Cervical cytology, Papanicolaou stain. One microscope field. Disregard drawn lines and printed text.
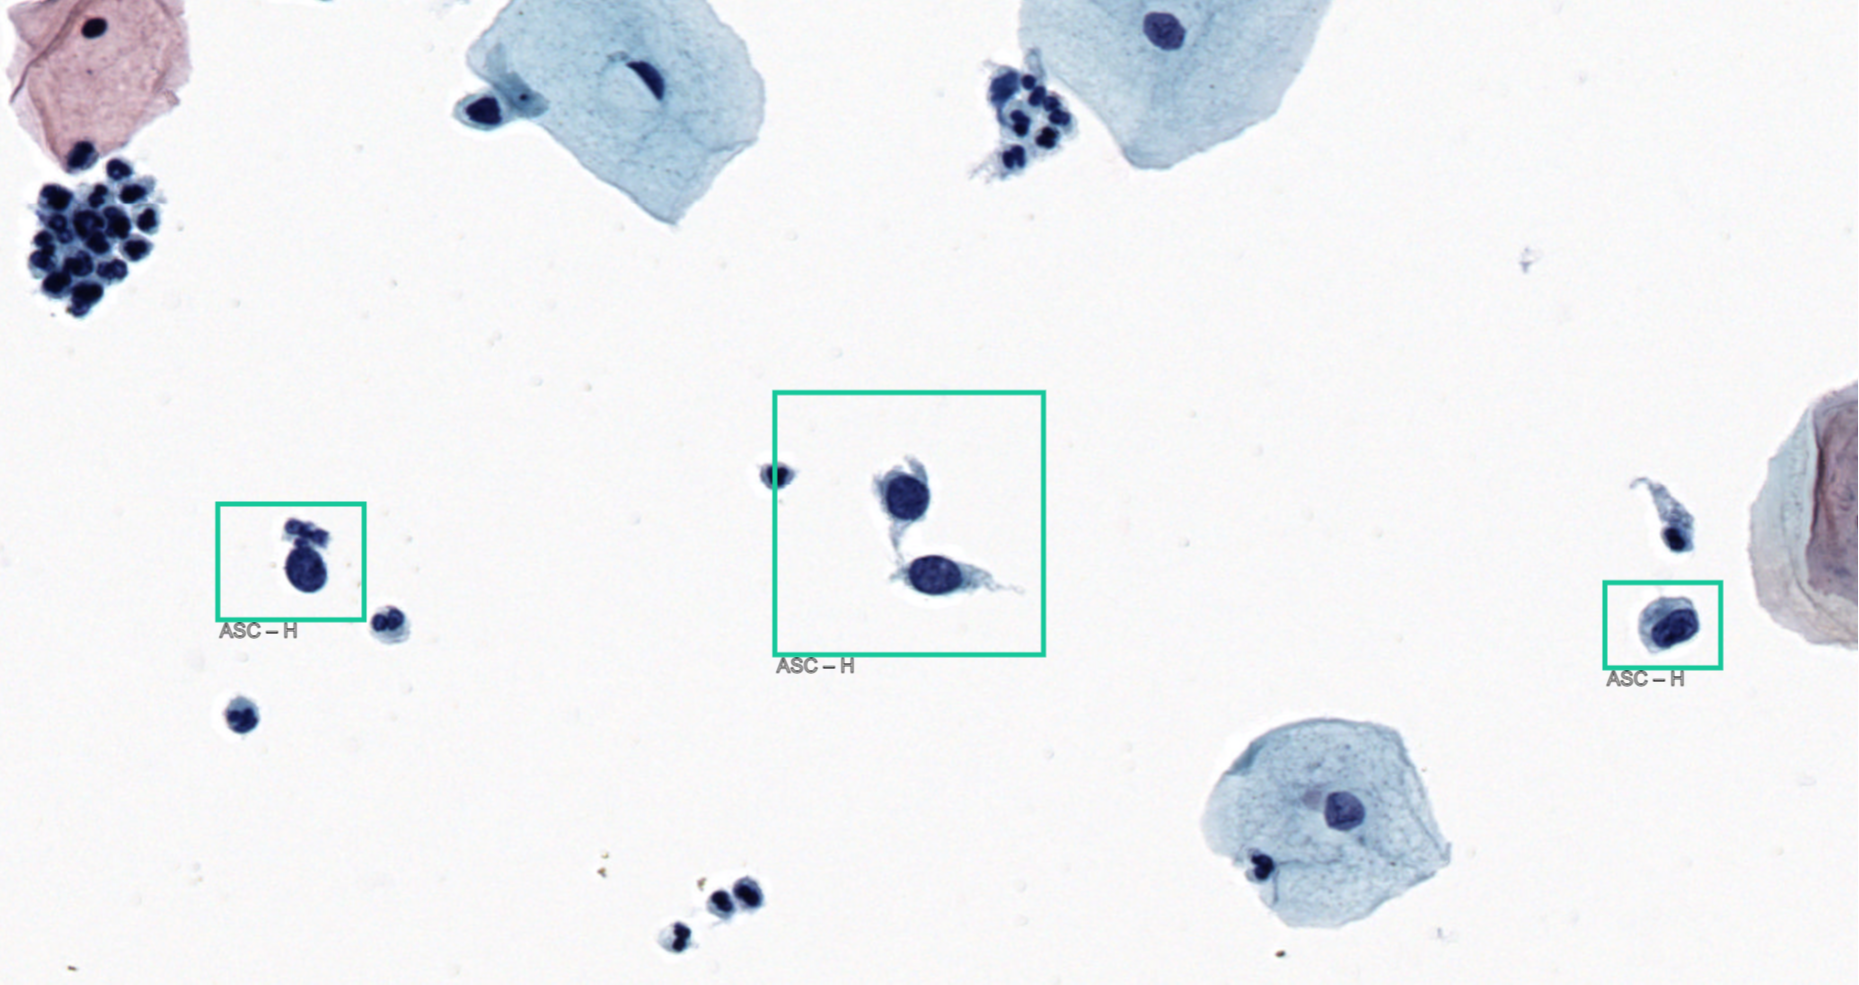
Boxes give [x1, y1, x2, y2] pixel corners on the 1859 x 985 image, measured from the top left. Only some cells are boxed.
Endocervical glandular cell(s) at [775, 393, 1044, 655]
Intermediate squamous cell(s) at [1166, 690, 1505, 972]